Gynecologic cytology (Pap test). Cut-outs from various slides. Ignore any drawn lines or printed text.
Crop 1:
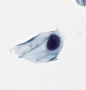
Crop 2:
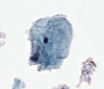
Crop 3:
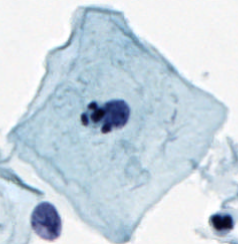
Crop 1: LSIL
Crop 2: superficial squamous cell(s)
Crop 3: intermediate squamous cell(s)